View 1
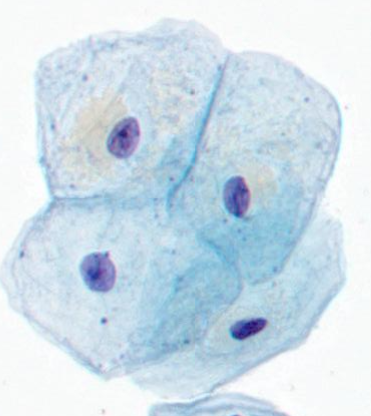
Papanicolaou-stained cervical cytology.
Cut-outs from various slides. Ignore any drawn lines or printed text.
Finding: intermediate squamous cell(s)
Category: normal cellular component
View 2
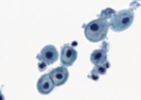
Finding: squamous metaplasia
Category: non-neoplastic finding